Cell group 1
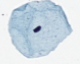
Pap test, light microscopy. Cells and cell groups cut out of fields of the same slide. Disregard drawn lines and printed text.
Interpretation: superficial squamous cell(s).
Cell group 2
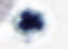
Neutrophil(s).
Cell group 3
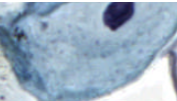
Interpretation: intermediate squamous cell(s).
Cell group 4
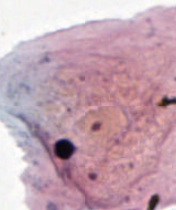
The finding here is superficial squamous cell(s).
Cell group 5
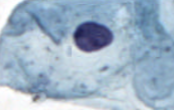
This shows intermediate squamous cell(s).
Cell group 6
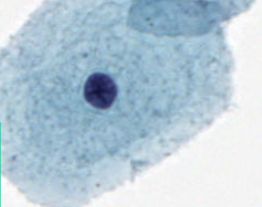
Intermediate squamous cell(s).
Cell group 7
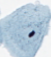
Interpretation: superficial squamous cell(s).
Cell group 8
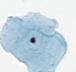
Interpretation: superficial squamous cell(s).